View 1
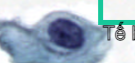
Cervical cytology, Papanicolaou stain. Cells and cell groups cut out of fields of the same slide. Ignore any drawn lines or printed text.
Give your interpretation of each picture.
ASC-US. Category: epithelial cell abnormality, squamous.
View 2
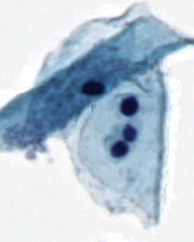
Read as intermediate squamous cell(s).
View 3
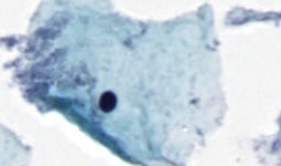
Superficial squamous cell(s). Category: normal cellular component.